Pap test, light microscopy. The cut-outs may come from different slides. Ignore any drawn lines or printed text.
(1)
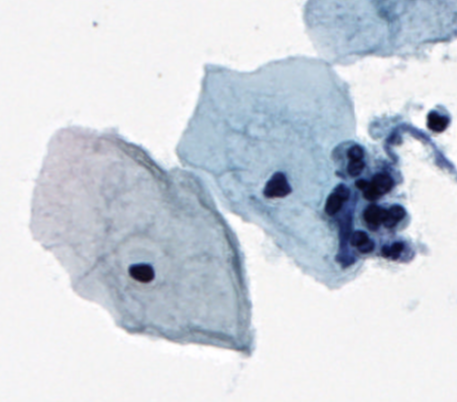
Superficial squamous cell(s). Category: normal cellular component.
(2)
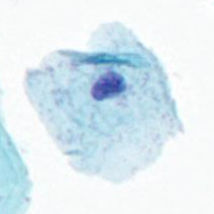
Read as intermediate squamous cell(s).
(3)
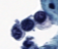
Atypical squamous cells, cannot exclude HSIL (ASC-H). Category: epithelial cell abnormality, squamous.
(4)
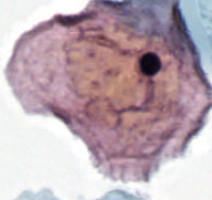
Seen here: superficial squamous cell(s) (category: normal cellular component).
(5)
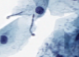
This shows Candida spp.